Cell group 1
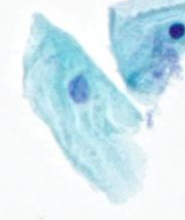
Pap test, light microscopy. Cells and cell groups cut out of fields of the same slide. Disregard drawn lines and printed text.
Finding: intermediate squamous cell(s)
Category: normal cellular component
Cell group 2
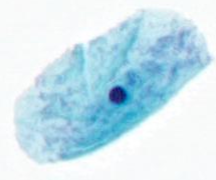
Finding: intermediate squamous cell(s)
Category: normal cellular component
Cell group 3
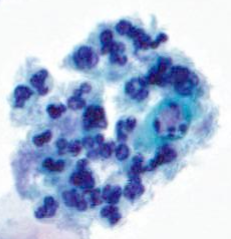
Finding: neutrophil(s)
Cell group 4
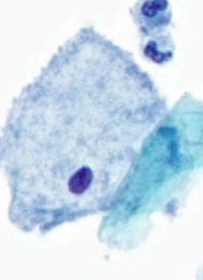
Finding: Gardnerella vaginalis (shift in flora suggestive of bacterial vaginosis)
Category: organism
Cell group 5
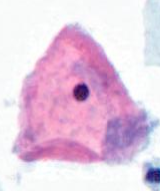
Finding: superficial squamous cell(s)
Category: normal cellular component
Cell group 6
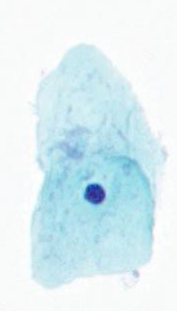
Finding: intermediate squamous cell(s)
Category: normal cellular component